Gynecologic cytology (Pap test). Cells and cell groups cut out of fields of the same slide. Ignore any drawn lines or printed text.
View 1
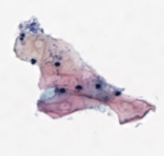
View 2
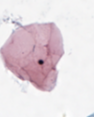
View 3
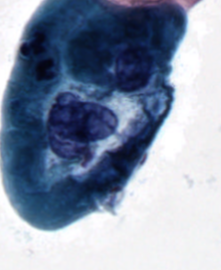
View 1: superficial squamous cell(s)
View 2: superficial squamous cell(s)
View 3: LSIL